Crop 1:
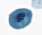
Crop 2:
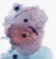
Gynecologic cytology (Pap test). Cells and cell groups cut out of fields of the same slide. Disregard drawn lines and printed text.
Crop 1: parabasal cell(s)
Crop 2: superficial squamous cell(s)